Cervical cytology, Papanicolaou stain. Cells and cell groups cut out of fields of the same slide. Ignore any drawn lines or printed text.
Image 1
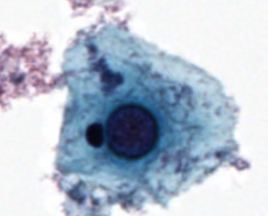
Seen here: squamous cell(s) with repair (category: non-neoplastic finding).
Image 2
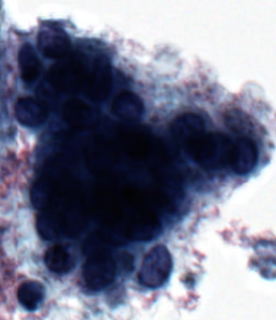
The finding here is endometrial cells.
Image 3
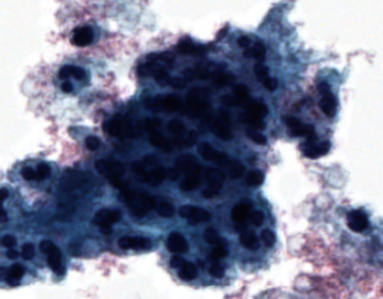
Interpretation: neutrophil(s).
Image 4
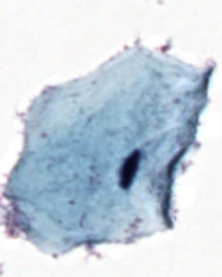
Superficial squamous cell(s).
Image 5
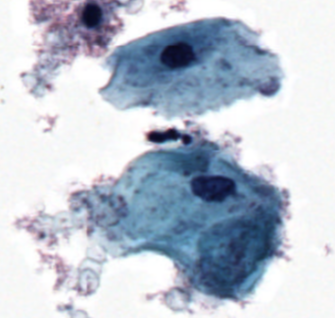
The finding here is intermediate squamous cell(s).
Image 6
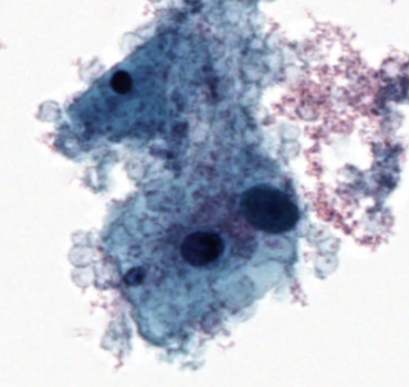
This shows intermediate squamous cell(s).